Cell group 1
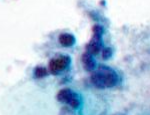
Cervical Pap test under the microscope.
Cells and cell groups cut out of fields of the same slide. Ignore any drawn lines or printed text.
Finding: polymorphonuclear neutrophil(s)
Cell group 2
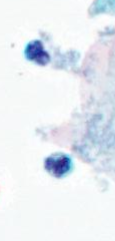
Finding: polymorphonuclear neutrophil(s)
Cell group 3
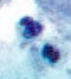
Finding: polymorphonuclear neutrophil(s)
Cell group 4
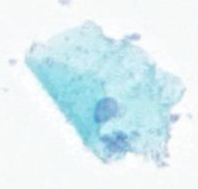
Finding: intermediate squamous cell(s)
Category: normal cellular component
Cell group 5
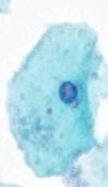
Finding: intermediate squamous cell(s)
Category: normal cellular component
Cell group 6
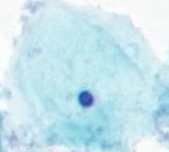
Finding: superficial squamous cell(s)
Category: normal cellular component